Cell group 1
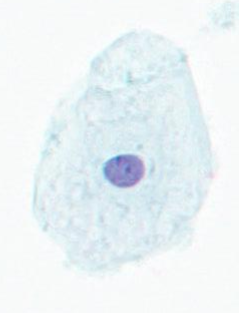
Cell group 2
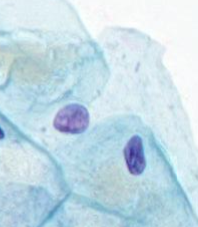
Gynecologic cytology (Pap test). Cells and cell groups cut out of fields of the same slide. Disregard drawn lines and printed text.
Cell group 1: intermediate squamous cell(s)
Cell group 2: intermediate squamous cell(s)